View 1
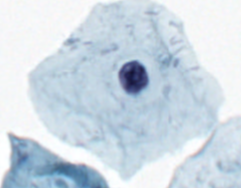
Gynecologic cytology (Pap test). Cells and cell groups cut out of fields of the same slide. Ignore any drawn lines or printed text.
Intermediate squamous cell(s). Category: normal cellular component.
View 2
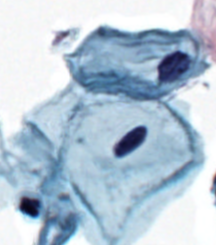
The finding here is superficial squamous cell(s).